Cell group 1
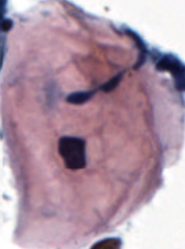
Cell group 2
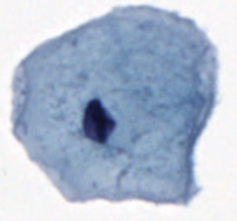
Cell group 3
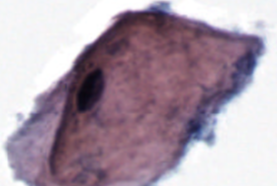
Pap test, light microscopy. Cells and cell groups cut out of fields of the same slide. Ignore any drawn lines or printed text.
{"cell_group_1": "superficial squamous cell(s)", "cell_group_2": "superficial squamous cell(s)", "cell_group_3": "superficial squamous cell(s)"}